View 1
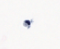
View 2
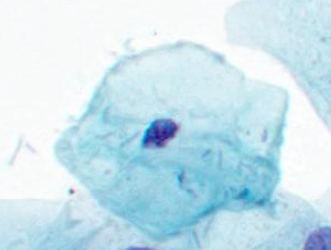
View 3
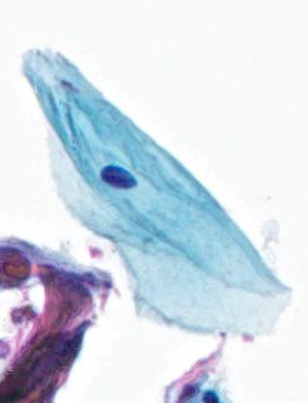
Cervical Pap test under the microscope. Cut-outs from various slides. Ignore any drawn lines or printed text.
{"view_1": "neutrophil(s)", "view_2": "superficial squamous cell(s)", "view_3": "superficial squamous cell(s)"}